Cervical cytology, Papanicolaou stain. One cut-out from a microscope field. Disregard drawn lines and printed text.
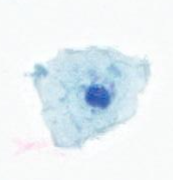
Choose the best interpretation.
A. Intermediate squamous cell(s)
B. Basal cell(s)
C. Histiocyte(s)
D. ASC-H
A. Intermediate squamous cell(s)